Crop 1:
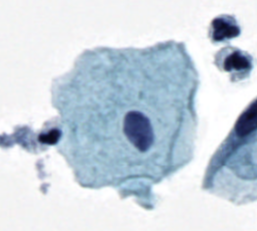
Cervical Pap test under the microscope.
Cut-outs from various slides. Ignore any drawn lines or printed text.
Intermediate squamous cell(s).
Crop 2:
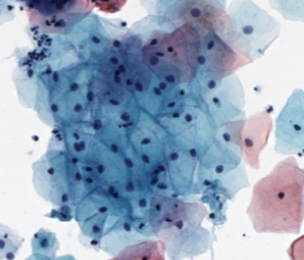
This shows intermediate squamous cell(s).